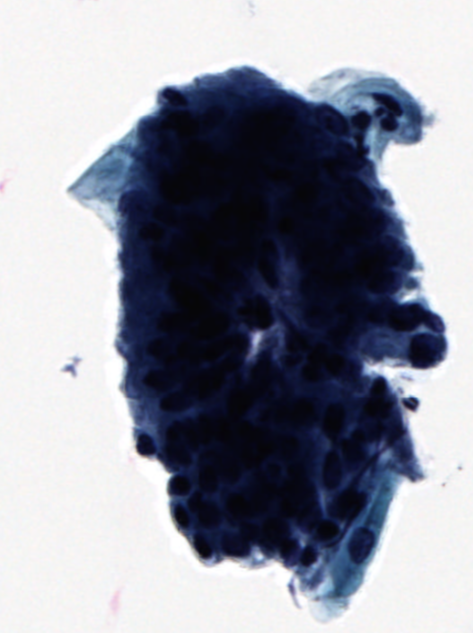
Gynecologic cytology (Pap test).
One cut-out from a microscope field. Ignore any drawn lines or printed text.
Endocervical cell(s).